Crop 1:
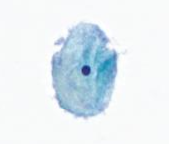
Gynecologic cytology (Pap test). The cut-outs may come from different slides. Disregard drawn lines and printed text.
This shows superficial squamous cell(s).
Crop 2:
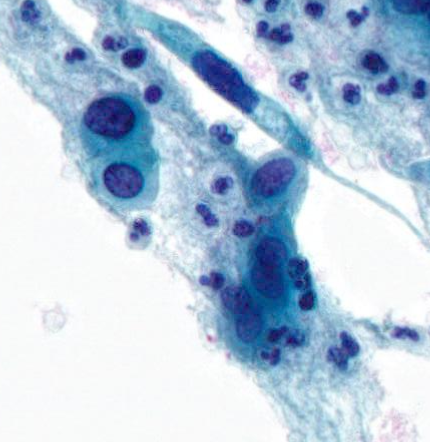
Read as high-grade squamous intraepithelial lesion (HSIL).
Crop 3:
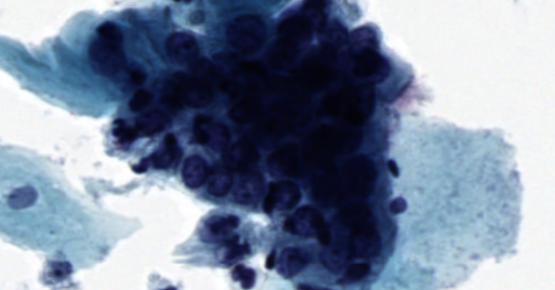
Read as endocervical cell(s).
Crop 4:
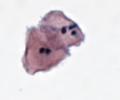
Interpretation: superficial squamous cell(s).